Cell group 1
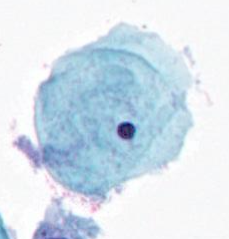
Cervical cytology, Papanicolaou stain.
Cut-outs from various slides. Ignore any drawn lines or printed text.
{"finding": "superficial squamous cell(s)", "category": "normal cellular component"}
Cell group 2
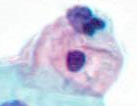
{"finding": "ASC-US", "category": "epithelial cell abnormality, squamous"}
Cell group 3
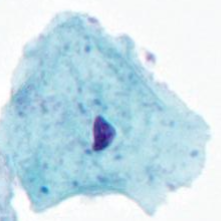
{"finding": "intermediate squamous cell(s)", "category": "normal cellular component"}
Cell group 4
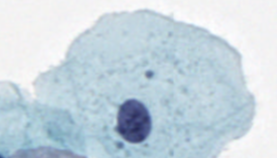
{"finding": "intermediate squamous cell(s)", "category": "normal cellular component"}